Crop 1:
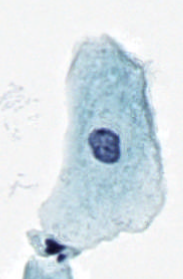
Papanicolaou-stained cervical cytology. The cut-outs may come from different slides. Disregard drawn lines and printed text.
Intermediate squamous cell(s). Category: normal cellular component.
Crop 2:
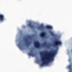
This shows Gardnerella vaginalis.
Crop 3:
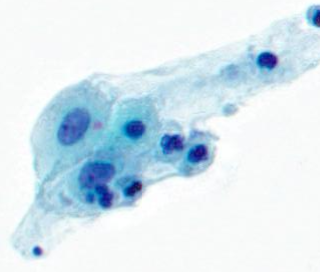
This shows parabasal cell(s).
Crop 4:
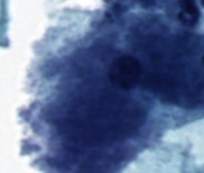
The finding here is Gardnerella vaginalis.
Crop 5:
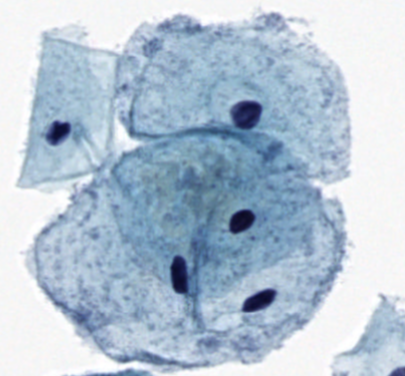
This shows superficial squamous cell(s).
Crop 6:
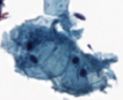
Interpretation: Gardnerella vaginalis.
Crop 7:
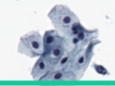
Interpretation: intermediate squamous cell(s).
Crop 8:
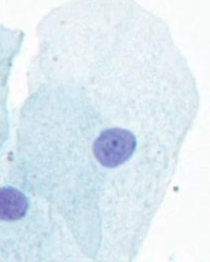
Read as intermediate squamous cell(s).